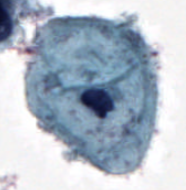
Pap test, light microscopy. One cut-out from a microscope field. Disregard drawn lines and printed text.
Intermediate squamous cell(s). Category: normal cellular component.